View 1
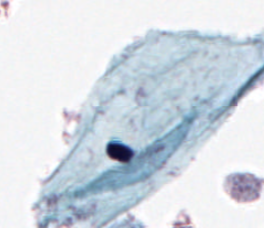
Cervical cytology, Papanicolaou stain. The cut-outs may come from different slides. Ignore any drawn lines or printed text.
Seen here: superficial squamous cell(s) (category: normal cellular component).
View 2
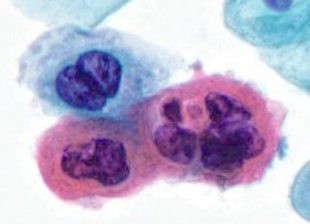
Squamous cell carcinoma. Category: epithelial cell abnormality, squamous.
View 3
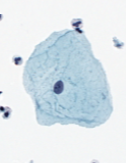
Intermediate squamous cell(s).
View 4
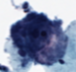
Interpretation: Gardnerella vaginalis.
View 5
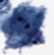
The finding here is Gardnerella vaginalis.
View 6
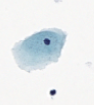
Seen here: superficial squamous cell(s) (category: normal cellular component).